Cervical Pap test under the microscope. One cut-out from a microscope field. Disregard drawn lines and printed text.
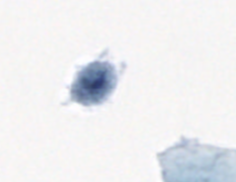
Interpretation: Trichomonas vaginalis.